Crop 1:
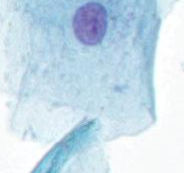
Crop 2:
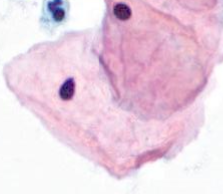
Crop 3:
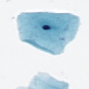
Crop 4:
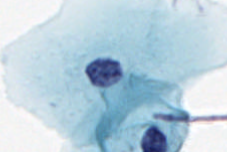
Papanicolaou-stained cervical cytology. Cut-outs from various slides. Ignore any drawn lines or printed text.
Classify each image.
Crop 1: intermediate squamous cell(s)
Crop 2: superficial squamous cell(s)
Crop 3: intermediate squamous cell(s)
Crop 4: intermediate squamous cell(s)